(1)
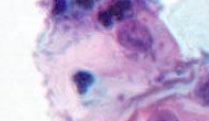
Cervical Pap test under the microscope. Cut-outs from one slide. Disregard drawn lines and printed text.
Superficial squamous cell(s). Category: normal cellular component.
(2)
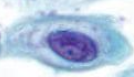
ASC-US.
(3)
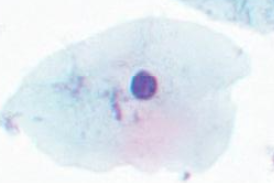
The finding here is superficial squamous cell(s).
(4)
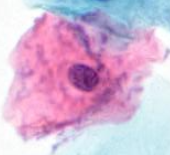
Superficial squamous cell(s).